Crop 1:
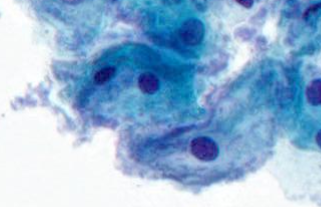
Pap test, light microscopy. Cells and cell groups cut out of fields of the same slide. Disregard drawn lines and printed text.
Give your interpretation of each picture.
Read as Gardnerella vaginalis.
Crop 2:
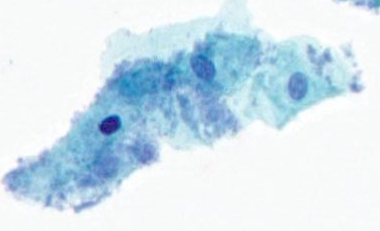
Interpretation: Gardnerella vaginalis.
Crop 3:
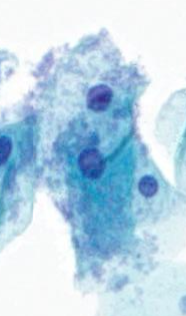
Interpretation: Gardnerella vaginalis.
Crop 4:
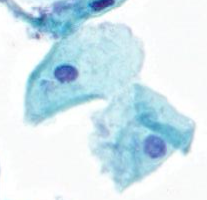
Intermediate squamous cell(s). Category: normal cellular component.
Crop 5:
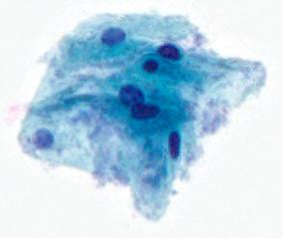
Gardnerella vaginalis. Category: organism.
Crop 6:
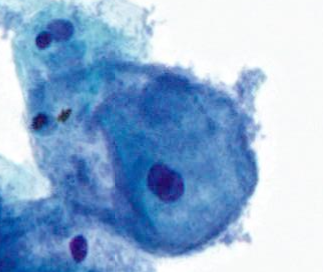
This shows Gardnerella vaginalis.